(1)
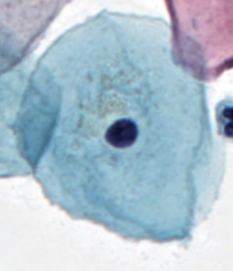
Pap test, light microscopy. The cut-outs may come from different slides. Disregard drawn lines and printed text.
Finding: intermediate squamous cell(s)
Category: normal cellular component
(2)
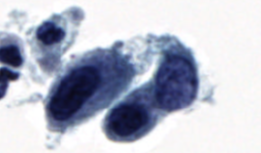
Finding: atypical squamous cells, cannot exclude HSIL (ASC-H)
Category: epithelial cell abnormality, squamous
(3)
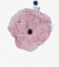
Finding: superficial squamous cell(s)
Category: normal cellular component
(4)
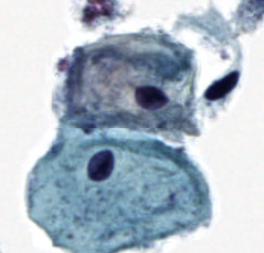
Finding: intermediate squamous cell(s)
Category: normal cellular component